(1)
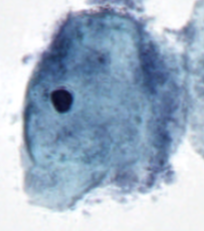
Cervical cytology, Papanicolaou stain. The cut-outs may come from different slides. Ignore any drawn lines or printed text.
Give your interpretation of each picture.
Read as superficial squamous cell(s).
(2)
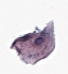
Superficial squamous cell(s).
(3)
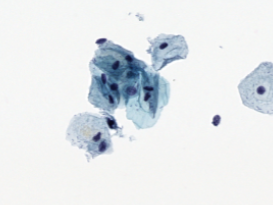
Seen here: intermediate squamous cell(s) (category: normal cellular component).
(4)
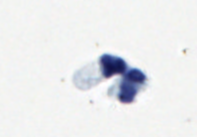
The finding here is neutrophil(s).
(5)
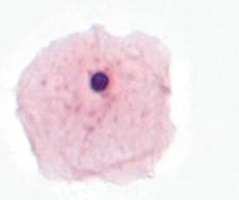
The finding here is superficial squamous cell(s).
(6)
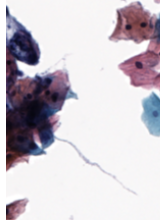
The finding here is Candida spp.